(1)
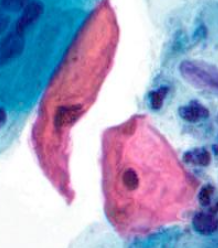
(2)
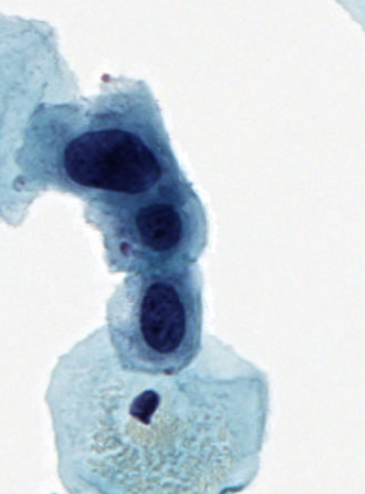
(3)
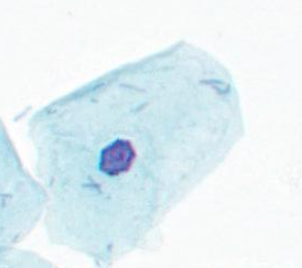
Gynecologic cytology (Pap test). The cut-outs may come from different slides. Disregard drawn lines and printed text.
Image 1: superficial squamous cell(s)
Image 2: ASC-H
Image 3: superficial squamous cell(s)